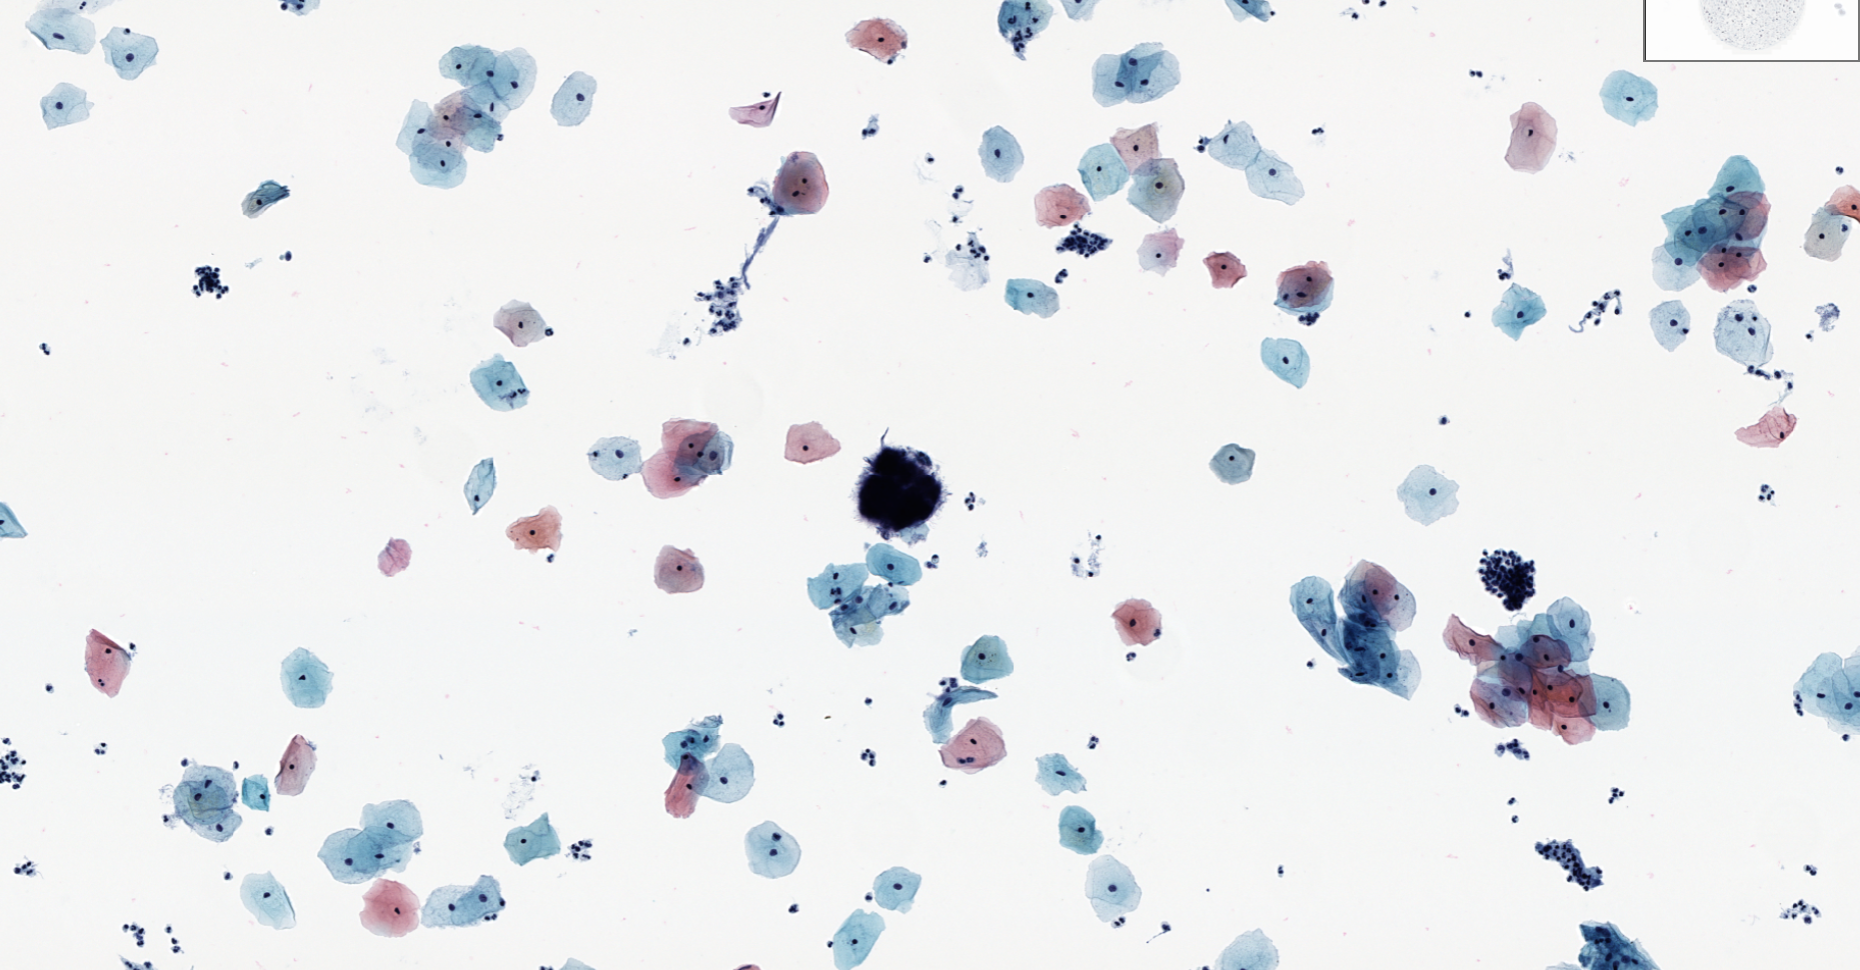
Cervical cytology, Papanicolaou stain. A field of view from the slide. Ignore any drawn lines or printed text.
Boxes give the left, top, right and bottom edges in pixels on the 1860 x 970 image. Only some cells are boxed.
1. Actinomyces spp.: left=813, top=423, right=970, bottom=560